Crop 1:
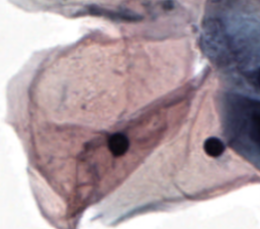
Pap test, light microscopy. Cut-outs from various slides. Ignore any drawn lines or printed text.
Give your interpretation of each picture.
Superficial squamous cell(s).
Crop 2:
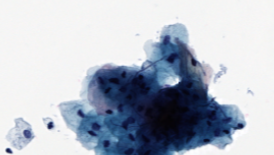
Fungal organisms morphologically consistent with Candida spp.
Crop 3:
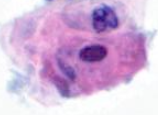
The finding here is superficial squamous cell(s).
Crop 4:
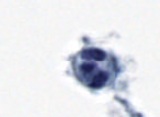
The finding here is polymorphonuclear neutrophil(s).
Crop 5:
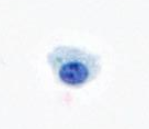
Read as histiocyte(s).
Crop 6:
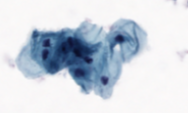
This shows intermediate squamous cell(s).
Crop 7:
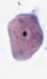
Read as superficial squamous cell(s).
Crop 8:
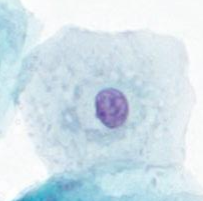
Intermediate squamous cell(s). Category: normal cellular component.